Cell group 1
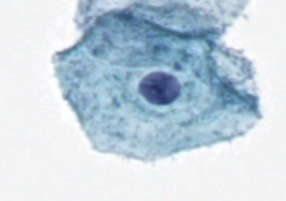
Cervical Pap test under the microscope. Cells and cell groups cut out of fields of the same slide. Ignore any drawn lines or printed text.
Interpretation: intermediate squamous cell(s).
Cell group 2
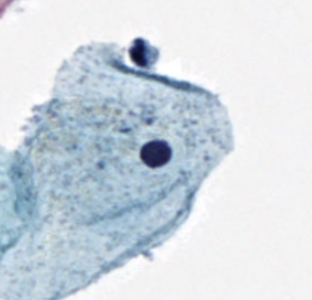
Interpretation: superficial squamous cell(s).
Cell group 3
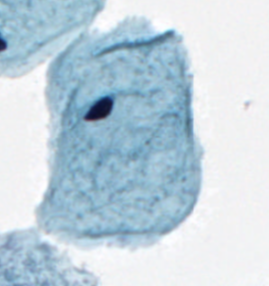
Superficial squamous cell(s). Category: normal cellular component.
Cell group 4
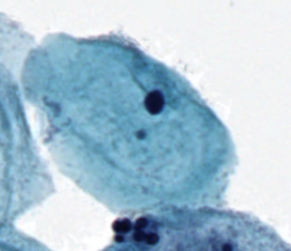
Superficial squamous cell(s). Category: normal cellular component.
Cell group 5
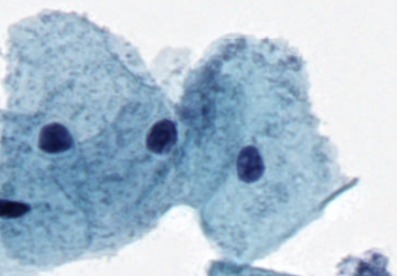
Read as intermediate squamous cell(s).